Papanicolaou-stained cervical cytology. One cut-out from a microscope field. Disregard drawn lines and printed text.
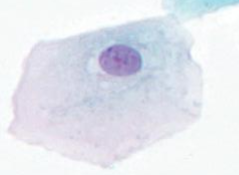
Intermediate squamous cell(s).